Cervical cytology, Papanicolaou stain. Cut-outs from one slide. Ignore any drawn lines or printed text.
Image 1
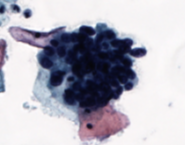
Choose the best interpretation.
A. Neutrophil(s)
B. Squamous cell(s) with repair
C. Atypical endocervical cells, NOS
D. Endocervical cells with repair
C. Atypical endocervical cells, NOS
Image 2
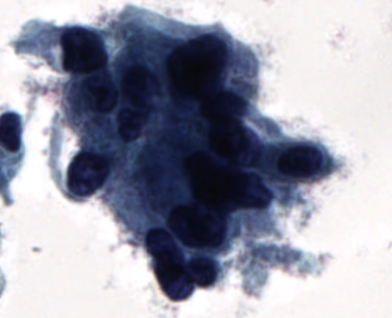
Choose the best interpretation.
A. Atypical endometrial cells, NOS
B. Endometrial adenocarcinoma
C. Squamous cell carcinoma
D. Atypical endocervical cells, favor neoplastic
D. Atypical endocervical cells, favor neoplastic